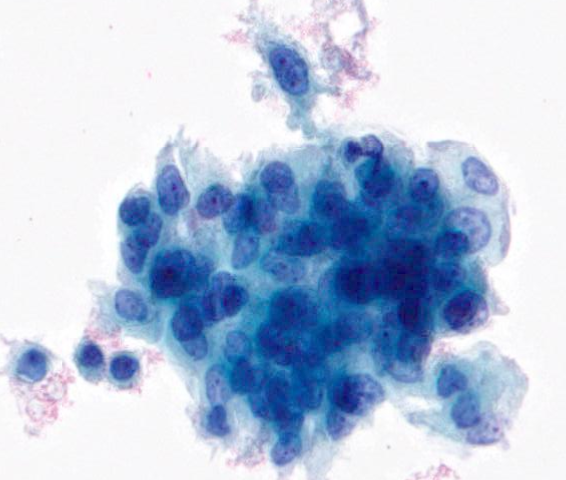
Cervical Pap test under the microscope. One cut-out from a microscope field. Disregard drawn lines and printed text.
{"finding": "HSIL", "category": "epithelial cell abnormality, squamous"}